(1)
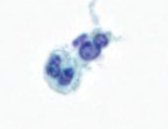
Gynecologic cytology (Pap test).
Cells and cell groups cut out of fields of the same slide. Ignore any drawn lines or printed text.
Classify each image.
Read as neutrophil(s).
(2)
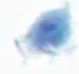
Seen here: Trichomonas vaginalis (category: organism).
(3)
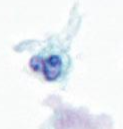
Neutrophil(s).
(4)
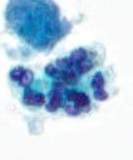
Neutrophil(s).